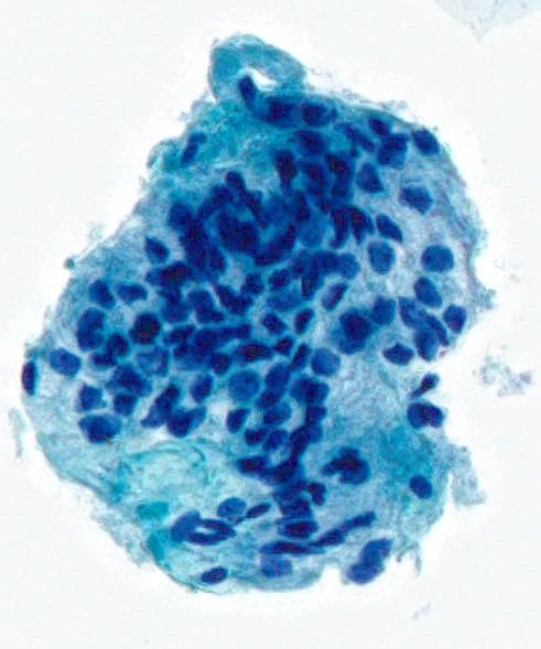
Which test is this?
Gynecologic cytology (Pap test).
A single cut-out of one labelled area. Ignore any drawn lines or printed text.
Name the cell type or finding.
Interpretation: endocervical glandular cell(s).